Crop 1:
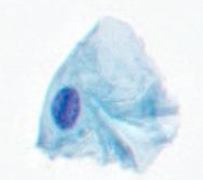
Pap test, light microscopy.
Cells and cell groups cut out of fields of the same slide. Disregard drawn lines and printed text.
Finding: ASC-US
Category: epithelial cell abnormality, squamous
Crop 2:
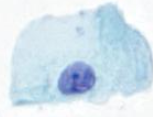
Finding: intermediate squamous cell(s)
Category: normal cellular component
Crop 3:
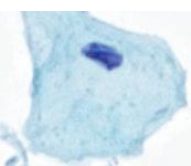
Finding: superficial squamous cell(s)
Category: normal cellular component